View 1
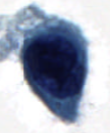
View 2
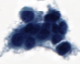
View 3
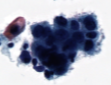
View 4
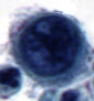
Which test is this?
Cervical Pap test under the microscope.
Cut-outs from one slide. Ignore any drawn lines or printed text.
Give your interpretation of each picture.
View 1: ASC-H
View 2: ASC-H
View 3: ASC-H
View 4: ASC-H